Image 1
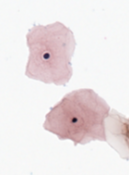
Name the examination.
Cervical cytology, Papanicolaou stain.
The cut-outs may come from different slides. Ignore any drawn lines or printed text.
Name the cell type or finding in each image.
This shows superficial squamous cell(s).
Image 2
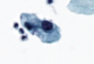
Read as low-grade squamous intraepithelial lesion (LSIL).
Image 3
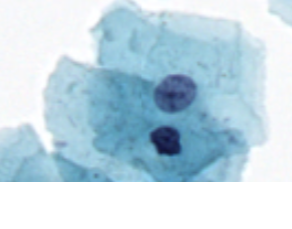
This shows intermediate squamous cell(s).
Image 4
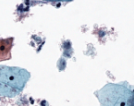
Read as Trichomonas vaginalis.
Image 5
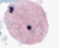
The finding here is superficial squamous cell(s).
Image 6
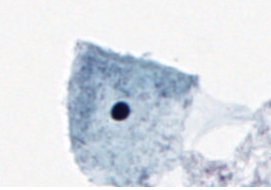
Shift in flora suggestive of bacterial vaginosis. Category: organism.
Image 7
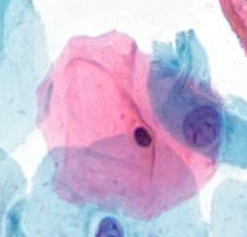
Seen here: superficial squamous cell(s) (category: normal cellular component).
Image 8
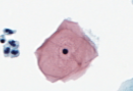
Read as superficial squamous cell(s).